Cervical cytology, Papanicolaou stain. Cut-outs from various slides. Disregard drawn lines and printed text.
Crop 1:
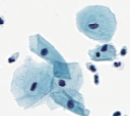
Finding: intermediate squamous cell(s)
Category: normal cellular component
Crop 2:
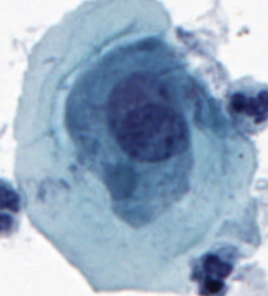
Finding: atypical squamous cells of undetermined significance (ASC-US)
Category: epithelial cell abnormality, squamous
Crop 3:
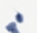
Finding: Trichomonas vaginalis
Category: organism